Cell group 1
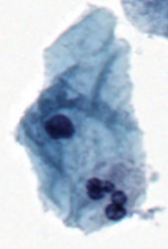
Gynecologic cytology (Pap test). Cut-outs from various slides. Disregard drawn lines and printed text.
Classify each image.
Read as intermediate squamous cell(s).
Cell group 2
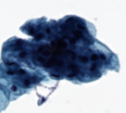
Interpretation: parabasal cell(s).
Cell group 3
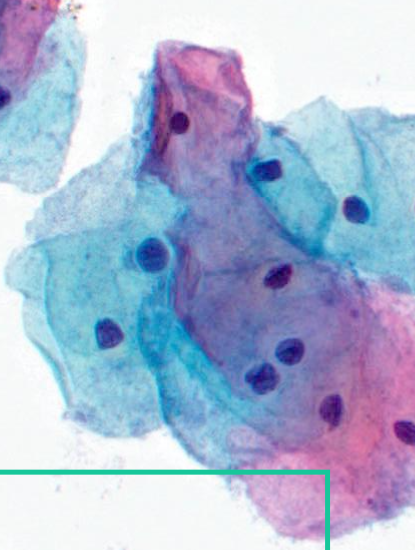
Read as superficial squamous cell(s).
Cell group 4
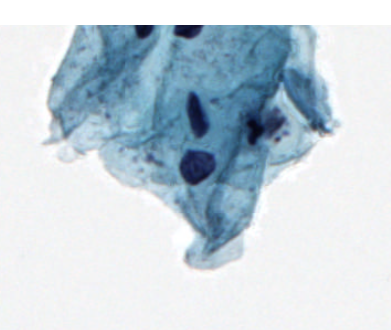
Interpretation: intermediate squamous cell(s).
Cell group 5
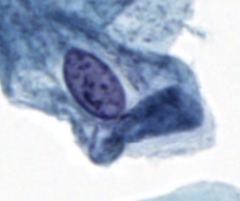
Read as LSIL.